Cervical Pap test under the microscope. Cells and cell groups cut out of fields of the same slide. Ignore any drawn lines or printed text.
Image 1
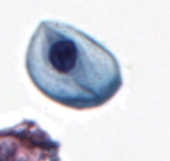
Atypical squamous cells of undetermined significance (ASC-US). Category: epithelial cell abnormality, squamous.
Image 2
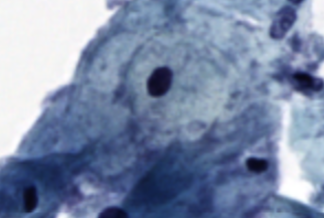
Seen here: Gardnerella vaginalis (category: organism).
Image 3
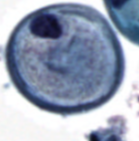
Atypical squamous cells of undetermined significance (ASC-US).
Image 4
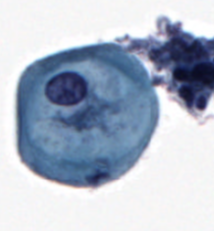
Atypical squamous cells of undetermined significance (ASC-US). Category: epithelial cell abnormality, squamous.
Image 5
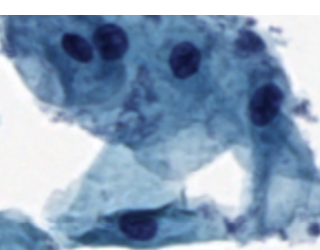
Intermediate squamous cell(s). Category: normal cellular component.
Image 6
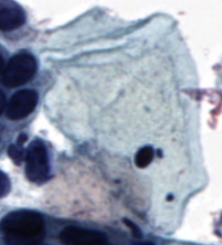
This shows superficial squamous cell(s).
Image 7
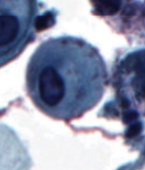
Interpretation: squamous metaplasia.
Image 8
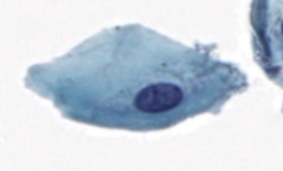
Squamous metaplasia.